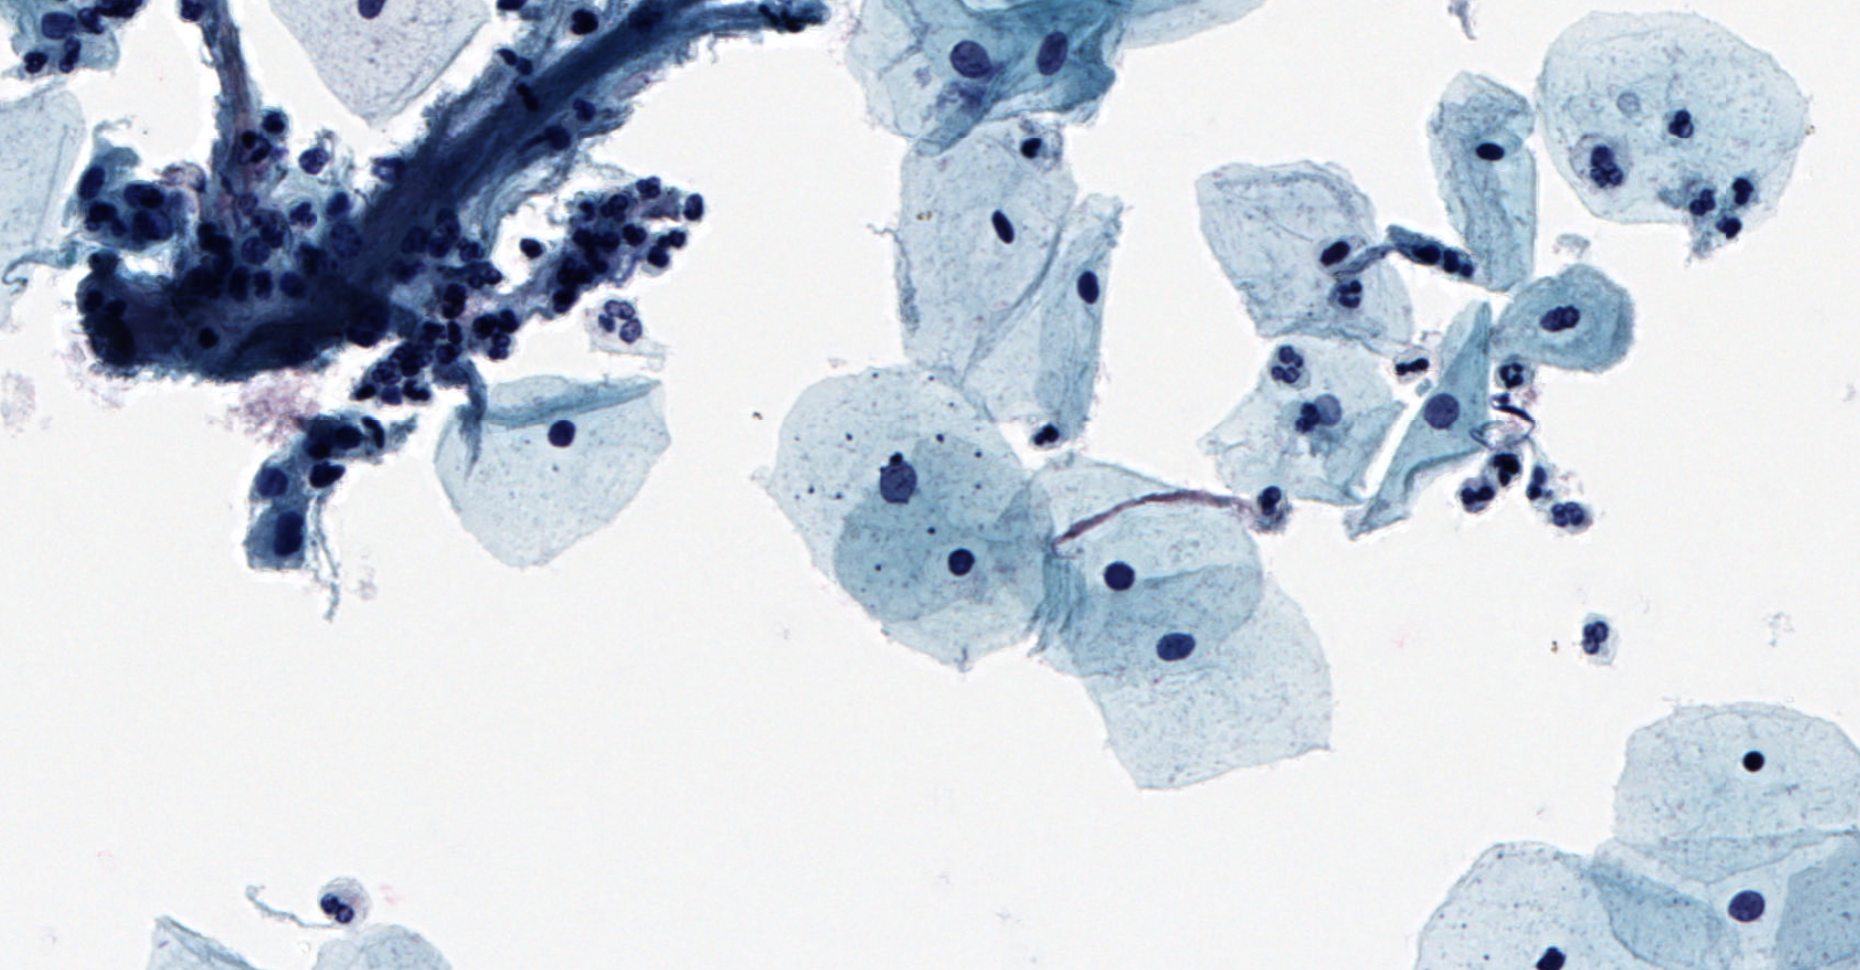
Cervical Pap test under the microscope.
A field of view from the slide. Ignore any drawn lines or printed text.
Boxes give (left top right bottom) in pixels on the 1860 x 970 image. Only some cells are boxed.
Polymorphonuclear neutrophil(s) at (284 831 422 945)
Superficial squamous cell(s) at (417 368 723 613)
Intermediate squamous cell(s) at (804 346 1379 895)
Superficial squamous cell(s) at (1431 0 1860 292)
Polymorphonuclear neutrophil(s) at (1552 602 1630 670)